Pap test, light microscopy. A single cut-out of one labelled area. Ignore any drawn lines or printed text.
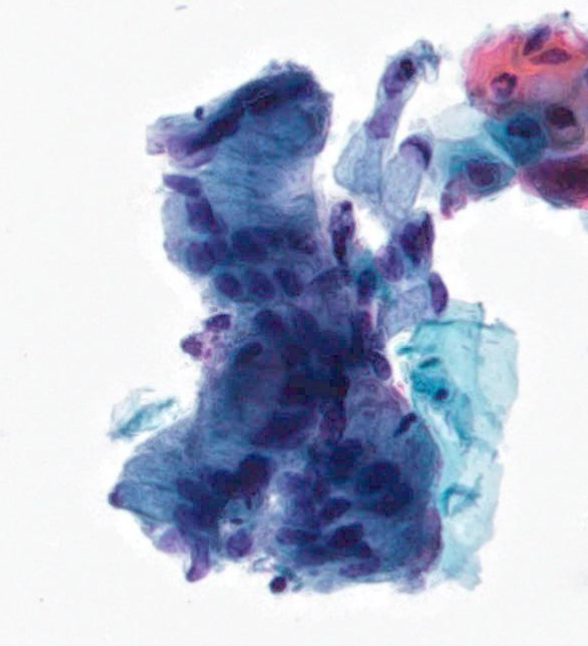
This shows endocervical cell(s).